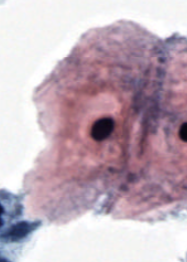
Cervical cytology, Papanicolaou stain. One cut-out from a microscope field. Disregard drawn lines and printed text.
The finding here is superficial squamous cell(s).